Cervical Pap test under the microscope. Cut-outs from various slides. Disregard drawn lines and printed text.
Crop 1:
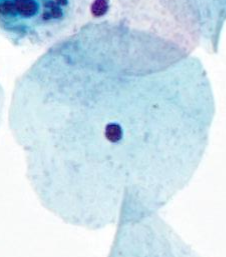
Intermediate squamous cell(s).
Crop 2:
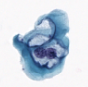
The finding here is LSIL.